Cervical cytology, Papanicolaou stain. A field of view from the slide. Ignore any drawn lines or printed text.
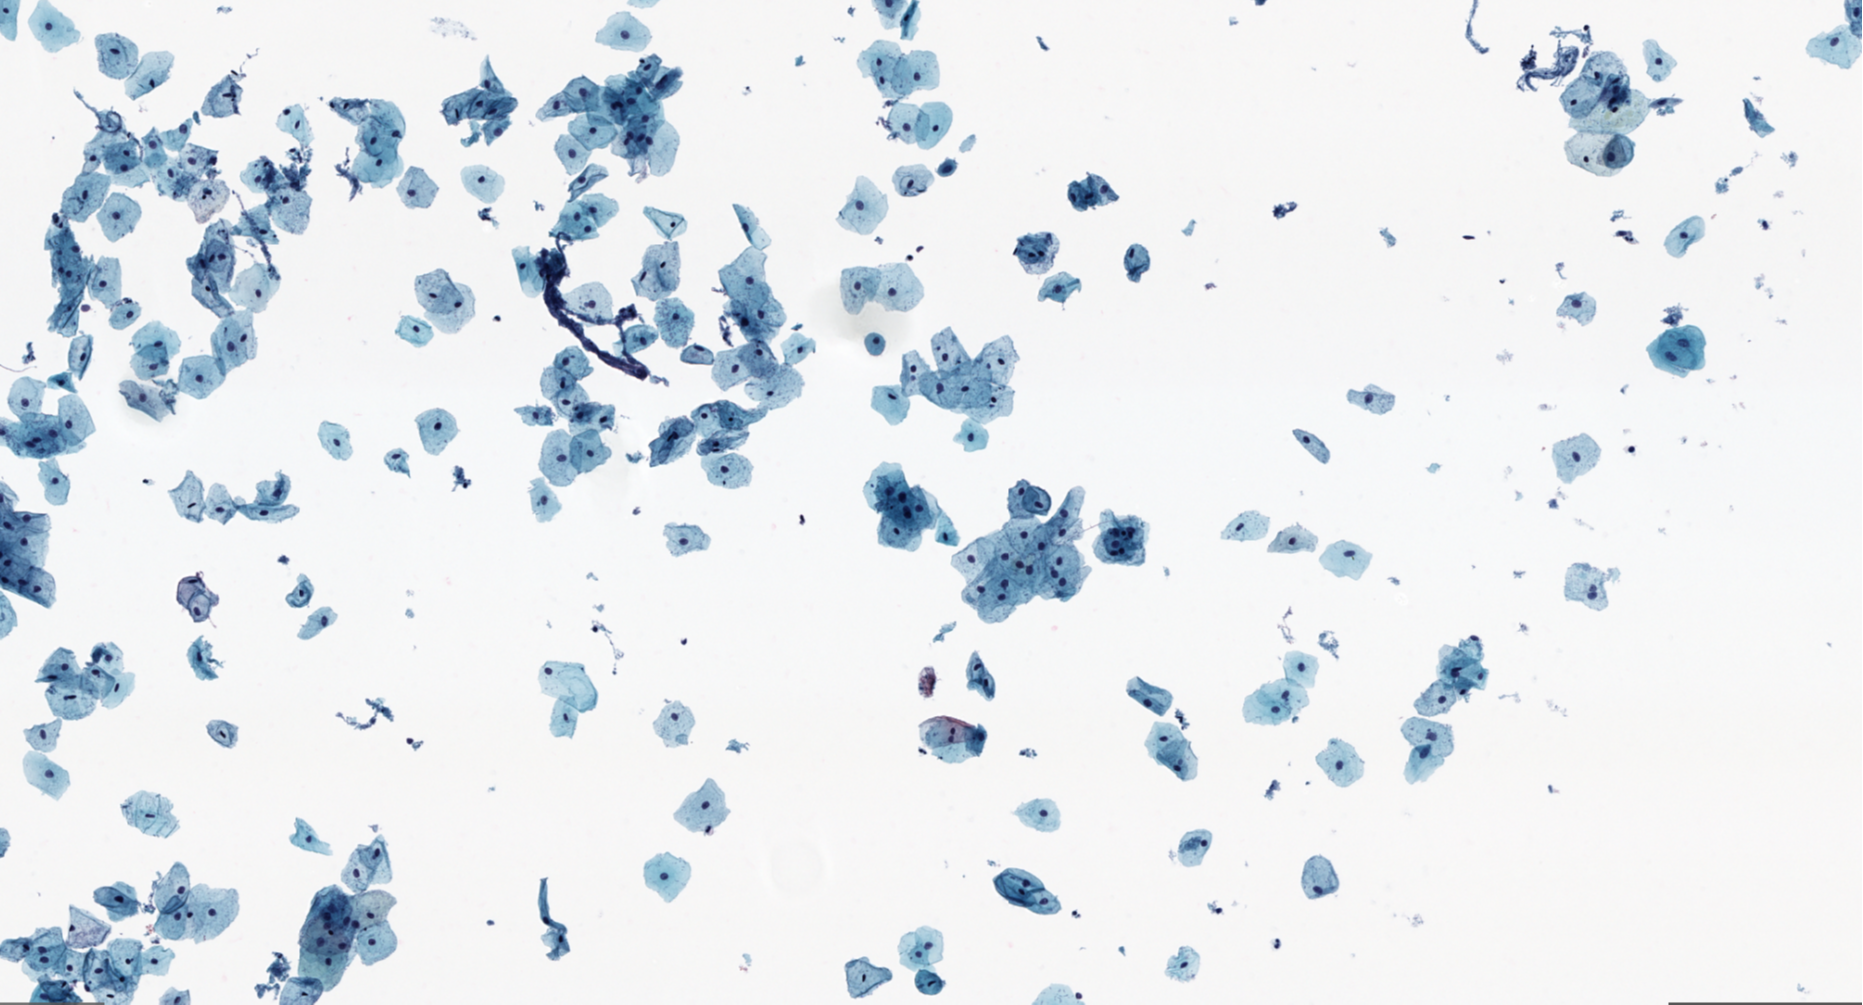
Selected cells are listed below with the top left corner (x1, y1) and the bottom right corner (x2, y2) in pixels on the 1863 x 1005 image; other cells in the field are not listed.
- x1=841, y1=443, x2=974, y2=570: intermediate squamous cell(s)